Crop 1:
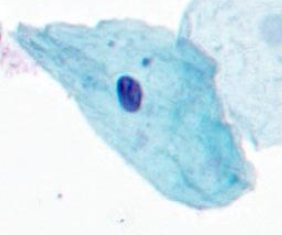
Papanicolaou-stained cervical cytology.
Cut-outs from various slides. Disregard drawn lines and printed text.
Finding: intermediate squamous cell(s)
Category: normal cellular component
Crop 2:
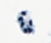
Finding: neutrophil(s)
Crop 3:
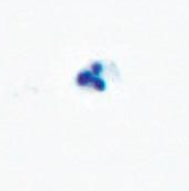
Finding: neutrophil(s)
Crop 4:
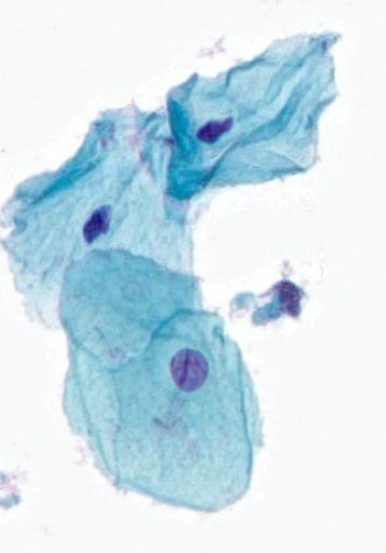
Finding: intermediate squamous cell(s)
Category: normal cellular component
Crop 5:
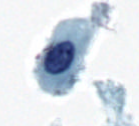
Finding: parabasal cell(s)
Category: normal cellular component
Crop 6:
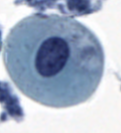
Finding: parabasal cell(s)
Category: normal cellular component